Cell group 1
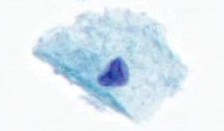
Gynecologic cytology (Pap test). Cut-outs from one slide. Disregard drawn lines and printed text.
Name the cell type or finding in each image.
Seen here: intermediate squamous cell(s) (category: normal cellular component).
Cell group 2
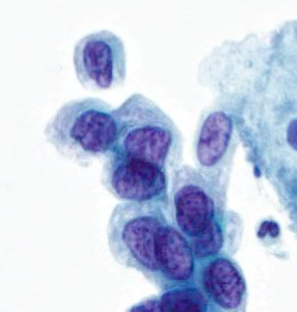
High-grade squamous intraepithelial lesion (HSIL).
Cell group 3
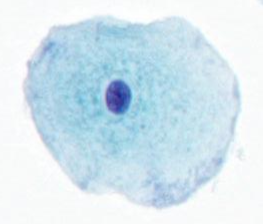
Interpretation: intermediate squamous cell(s).
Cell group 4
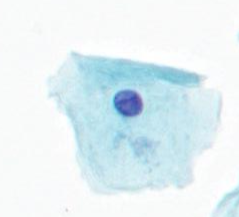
The finding here is intermediate squamous cell(s).
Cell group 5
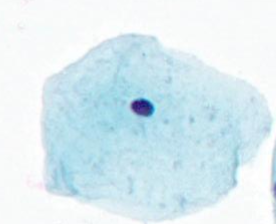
Seen here: superficial squamous cell(s) (category: normal cellular component).